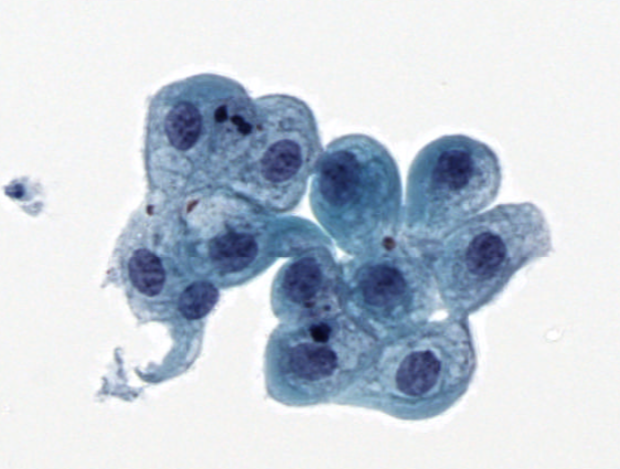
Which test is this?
Cervical cytology, Papanicolaou stain.
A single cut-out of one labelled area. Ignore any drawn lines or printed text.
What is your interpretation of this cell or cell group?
The finding here is squamous metaplasia.